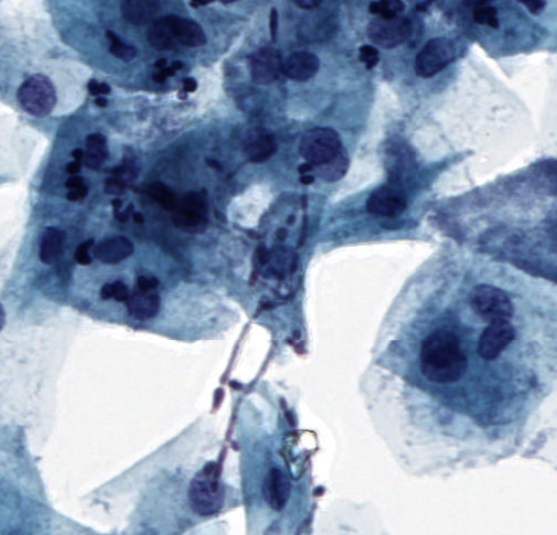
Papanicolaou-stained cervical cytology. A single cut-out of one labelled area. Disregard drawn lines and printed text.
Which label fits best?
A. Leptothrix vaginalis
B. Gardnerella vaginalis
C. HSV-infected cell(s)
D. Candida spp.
D. Candida spp.